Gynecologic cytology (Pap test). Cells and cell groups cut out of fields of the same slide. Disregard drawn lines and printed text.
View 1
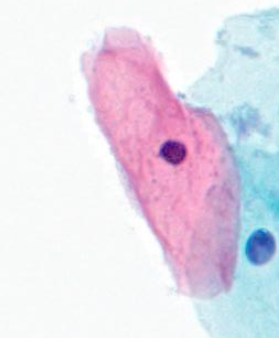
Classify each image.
The finding here is superficial squamous cell(s).
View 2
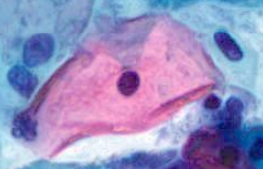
This shows superficial squamous cell(s).
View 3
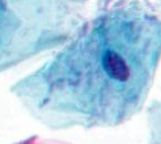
Gardnerella vaginalis (shift in flora suggestive of bacterial vaginosis).
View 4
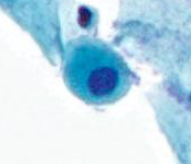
This shows squamous metaplasia.
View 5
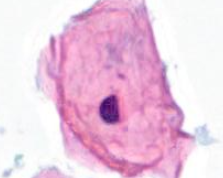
This shows superficial squamous cell(s).
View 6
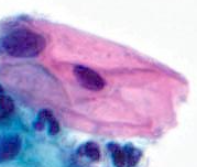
This shows superficial squamous cell(s).